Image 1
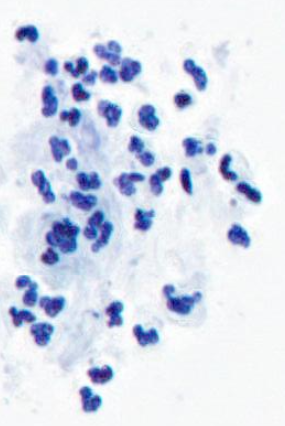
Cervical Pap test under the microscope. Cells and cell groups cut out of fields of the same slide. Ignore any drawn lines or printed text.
Polymorphonuclear neutrophil(s).
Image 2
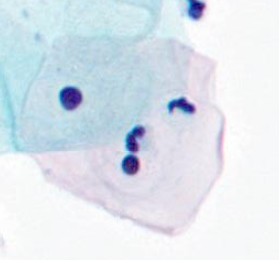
Superficial squamous cell(s). Category: normal cellular component.
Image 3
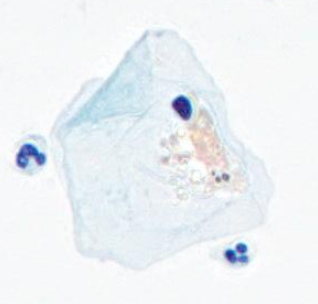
Read as superficial squamous cell(s).
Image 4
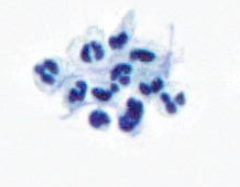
Read as polymorphonuclear neutrophil(s).
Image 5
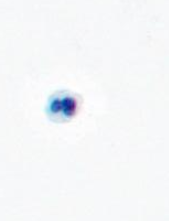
Read as polymorphonuclear neutrophil(s).